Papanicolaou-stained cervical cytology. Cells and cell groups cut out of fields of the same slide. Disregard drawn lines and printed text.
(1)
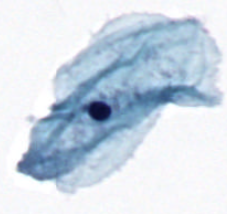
Finding: superficial squamous cell(s)
Category: normal cellular component
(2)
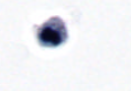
Finding: neutrophil(s)
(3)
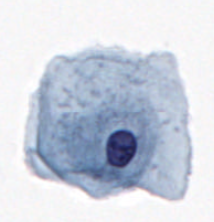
Finding: intermediate squamous cell(s)
Category: normal cellular component